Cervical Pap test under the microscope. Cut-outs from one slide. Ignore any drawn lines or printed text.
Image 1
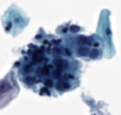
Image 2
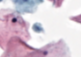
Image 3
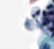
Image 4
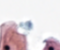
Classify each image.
Image 1: endocervical glandular cell(s)
Image 2: Trichomonas vaginalis
Image 3: Trichomonas vaginalis
Image 4: Trichomonas vaginalis